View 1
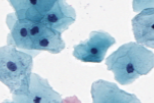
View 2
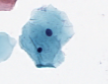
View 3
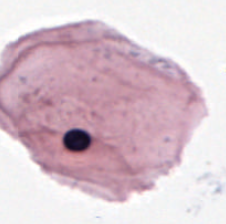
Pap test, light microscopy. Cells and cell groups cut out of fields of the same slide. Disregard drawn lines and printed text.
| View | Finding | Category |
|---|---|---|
| 1 | intermediate squamous cell(s) | normal cellular component |
| 2 | intermediate squamous cell(s) | normal cellular component |
| 3 | superficial squamous cell(s) | normal cellular component |